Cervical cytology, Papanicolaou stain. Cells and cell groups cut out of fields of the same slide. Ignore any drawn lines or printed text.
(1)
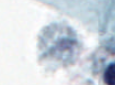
Trichomonas vaginalis. Category: organism.
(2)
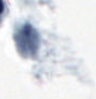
Trichomonas vaginalis.
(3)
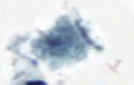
Trichomonas vaginalis. Category: organism.
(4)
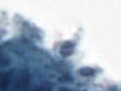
Trichomonas vaginalis.
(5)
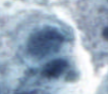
Interpretation: Trichomonas vaginalis.